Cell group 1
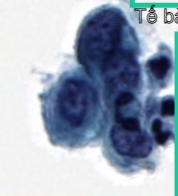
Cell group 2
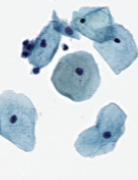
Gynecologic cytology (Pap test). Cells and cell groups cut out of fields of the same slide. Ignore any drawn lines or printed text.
Cell group 1: parabasal cell(s)
Cell group 2: intermediate squamous cell(s)